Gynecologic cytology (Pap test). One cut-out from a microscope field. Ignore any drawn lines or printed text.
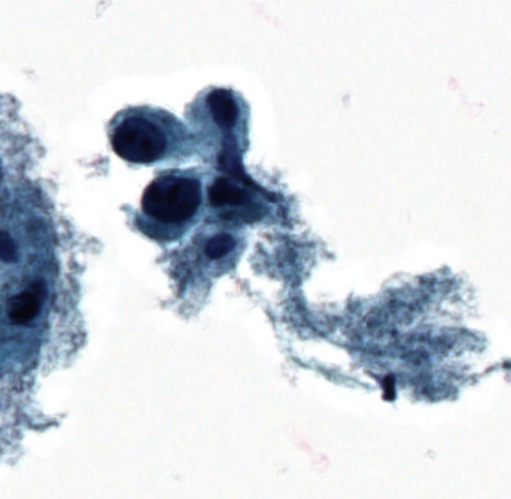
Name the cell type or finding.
The finding here is atypical endocervical cells, not otherwise specified.